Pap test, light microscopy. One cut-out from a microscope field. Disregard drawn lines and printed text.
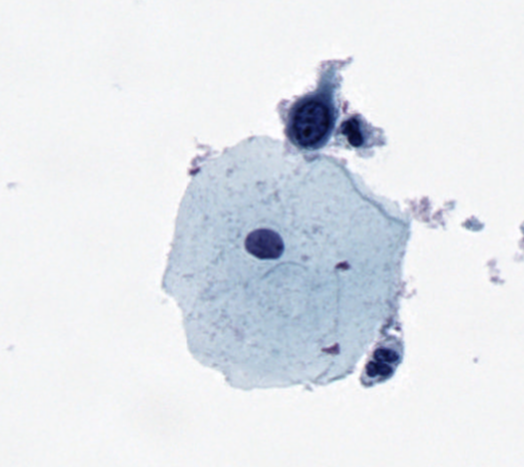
{"finding": "intermediate squamous cell(s)", "category": "normal cellular component"}